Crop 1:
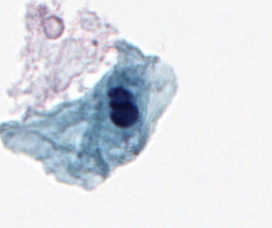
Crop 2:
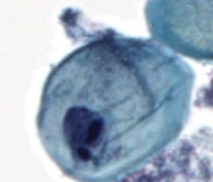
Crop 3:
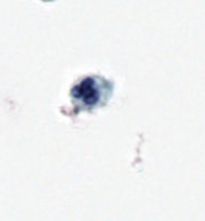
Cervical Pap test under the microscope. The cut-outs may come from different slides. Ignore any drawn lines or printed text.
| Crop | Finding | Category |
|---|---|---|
| 1 | intermediate squamous cell(s) | normal cellular component |
| 2 | atypical squamous cells of undetermined significance (ASC-US) | epithelial cell abnormality, squamous |
| 3 | neutrophil(s) | - |